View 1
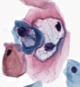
Cervical cytology, Papanicolaou stain.
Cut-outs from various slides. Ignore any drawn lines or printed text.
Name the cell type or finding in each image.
This shows LSIL.
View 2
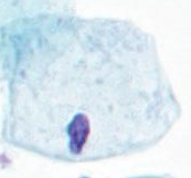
The finding here is superficial squamous cell(s).
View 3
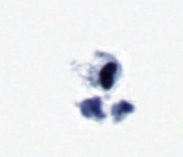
Read as neutrophil(s).
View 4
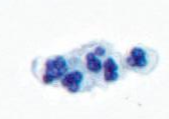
The finding here is neutrophil(s).
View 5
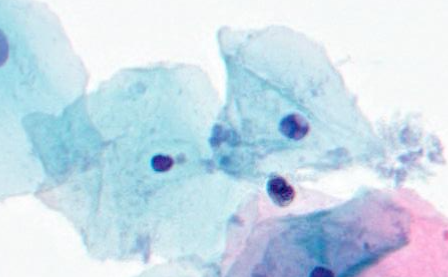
Superficial squamous cell(s).